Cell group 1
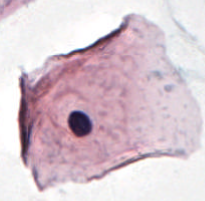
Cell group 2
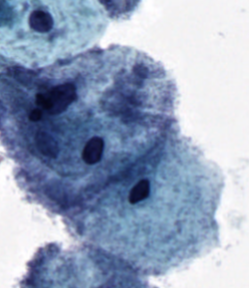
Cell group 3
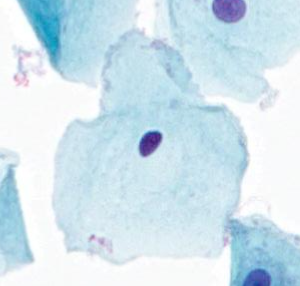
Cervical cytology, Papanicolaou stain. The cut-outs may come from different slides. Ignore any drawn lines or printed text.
Cell group 1: superficial squamous cell(s)
Cell group 2: Gardnerella vaginalis (shift in flora suggestive of bacterial vaginosis)
Cell group 3: superficial squamous cell(s)